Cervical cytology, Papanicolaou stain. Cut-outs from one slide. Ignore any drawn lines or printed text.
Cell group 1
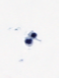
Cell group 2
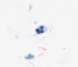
{"cell_group_1": "neutrophil(s)", "cell_group_2": "neutrophil(s)"}